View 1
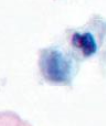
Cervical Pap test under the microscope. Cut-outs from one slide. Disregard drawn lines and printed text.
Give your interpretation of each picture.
Trichomonas vaginalis. Category: organism.
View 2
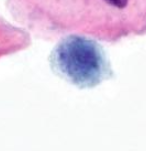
Seen here: Trichomonas vaginalis (category: organism).
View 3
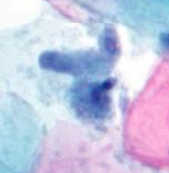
Interpretation: Trichomonas vaginalis.